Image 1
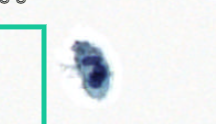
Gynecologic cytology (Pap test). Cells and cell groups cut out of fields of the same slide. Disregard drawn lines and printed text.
Finding: neutrophil(s)
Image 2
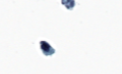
Finding: parabasal cell(s)
Category: normal cellular component
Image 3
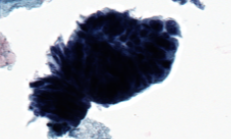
Finding: atypical glandular cells, favor neoplastic
Category: epithelial cell abnormality, glandular
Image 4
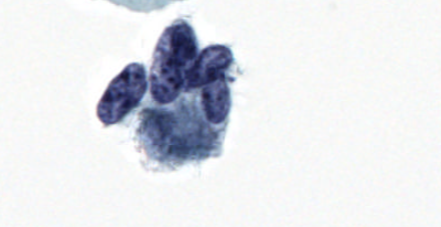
Finding: atypical glandular cells, favor neoplastic
Category: epithelial cell abnormality, glandular
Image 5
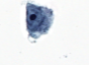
Finding: squamous metaplasia
Category: non-neoplastic finding